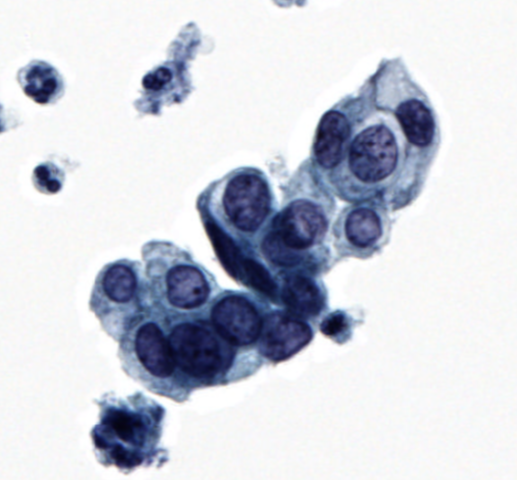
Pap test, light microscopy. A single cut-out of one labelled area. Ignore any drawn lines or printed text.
This shows HSIL.